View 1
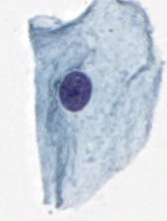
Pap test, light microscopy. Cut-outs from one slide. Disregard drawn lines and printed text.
Intermediate squamous cell(s). Category: normal cellular component.
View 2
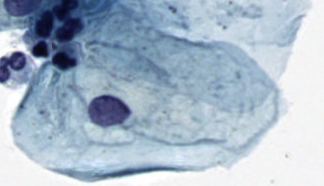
Seen here: intermediate squamous cell(s) (category: normal cellular component).